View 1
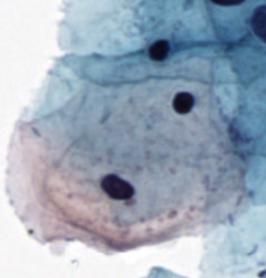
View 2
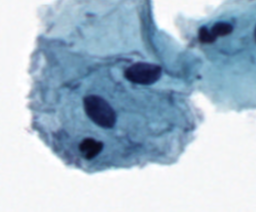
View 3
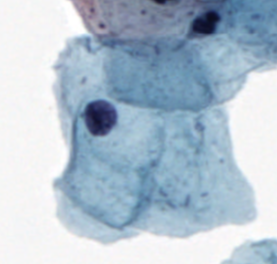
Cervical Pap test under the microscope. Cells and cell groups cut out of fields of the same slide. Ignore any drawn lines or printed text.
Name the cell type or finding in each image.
View 1: superficial squamous cell(s)
View 2: intermediate squamous cell(s)
View 3: intermediate squamous cell(s)